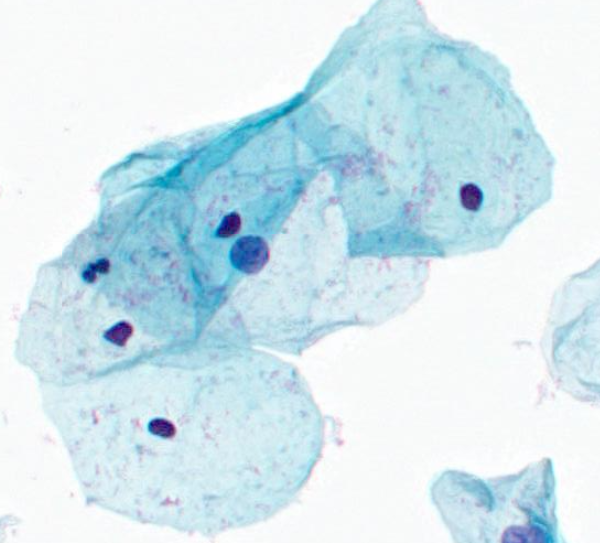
Cervical Pap test under the microscope.
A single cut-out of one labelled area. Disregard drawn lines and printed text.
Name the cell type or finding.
The finding here is superficial squamous cell(s).